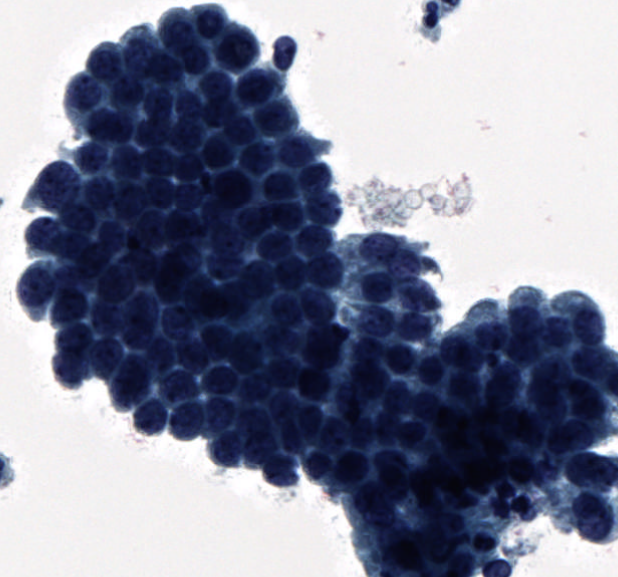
Cervical Pap test under the microscope.
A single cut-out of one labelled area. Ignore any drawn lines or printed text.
Finding: endocervical glandular cell(s)
Category: normal cellular component